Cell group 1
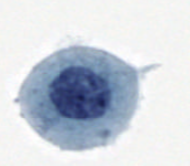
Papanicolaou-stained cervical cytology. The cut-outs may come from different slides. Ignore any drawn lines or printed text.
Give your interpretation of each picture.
Read as squamous cell(s) with repair.
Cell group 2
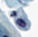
Seen here: LSIL (category: epithelial cell abnormality, squamous).
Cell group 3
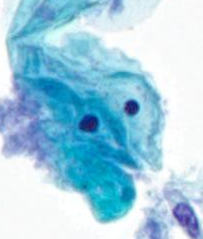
Intermediate squamous cell(s).
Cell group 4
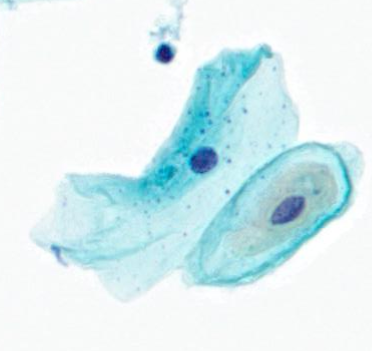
The finding here is intermediate squamous cell(s).
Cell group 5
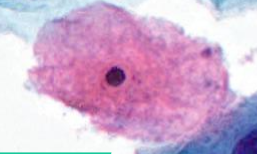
Interpretation: superficial squamous cell(s).
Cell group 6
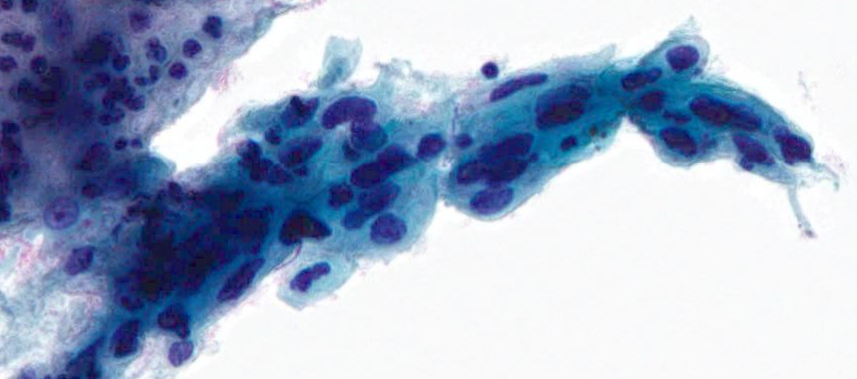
This shows squamous cell carcinoma.